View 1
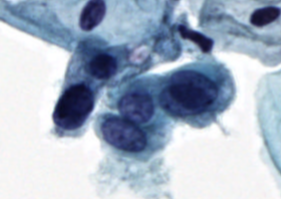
Cervical Pap test under the microscope.
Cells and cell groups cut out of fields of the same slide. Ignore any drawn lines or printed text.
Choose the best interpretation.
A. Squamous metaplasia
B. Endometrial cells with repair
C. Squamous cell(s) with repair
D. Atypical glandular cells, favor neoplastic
A. Squamous metaplasia
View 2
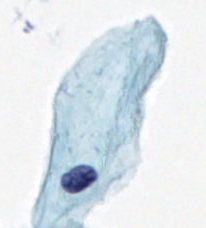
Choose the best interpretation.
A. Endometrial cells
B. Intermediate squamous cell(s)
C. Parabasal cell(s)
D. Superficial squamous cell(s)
B. Intermediate squamous cell(s)
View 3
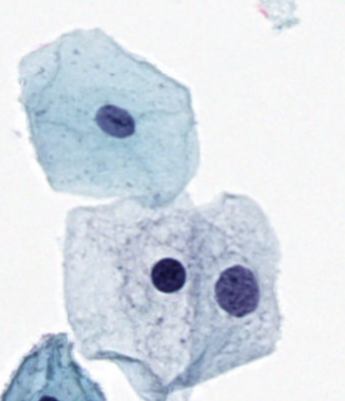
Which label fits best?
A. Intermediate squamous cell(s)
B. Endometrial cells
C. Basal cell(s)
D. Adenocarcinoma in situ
A. Intermediate squamous cell(s)